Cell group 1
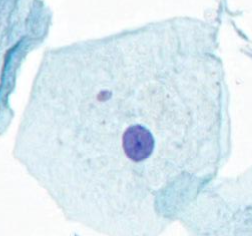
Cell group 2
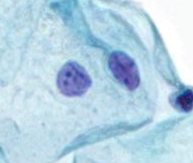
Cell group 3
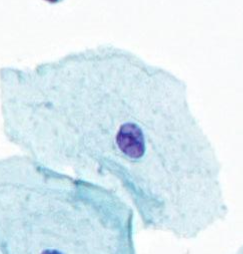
Papanicolaou-stained cervical cytology.
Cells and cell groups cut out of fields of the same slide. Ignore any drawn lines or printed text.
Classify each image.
Cell group 1: intermediate squamous cell(s)
Cell group 2: intermediate squamous cell(s)
Cell group 3: intermediate squamous cell(s)